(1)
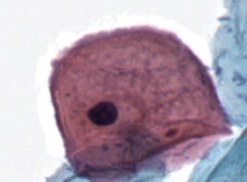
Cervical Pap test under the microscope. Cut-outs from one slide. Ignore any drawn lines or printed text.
Interpretation: superficial squamous cell(s).
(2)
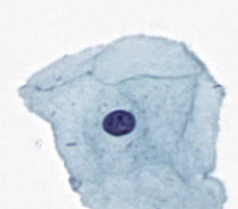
Parabasal cell(s). Category: normal cellular component.